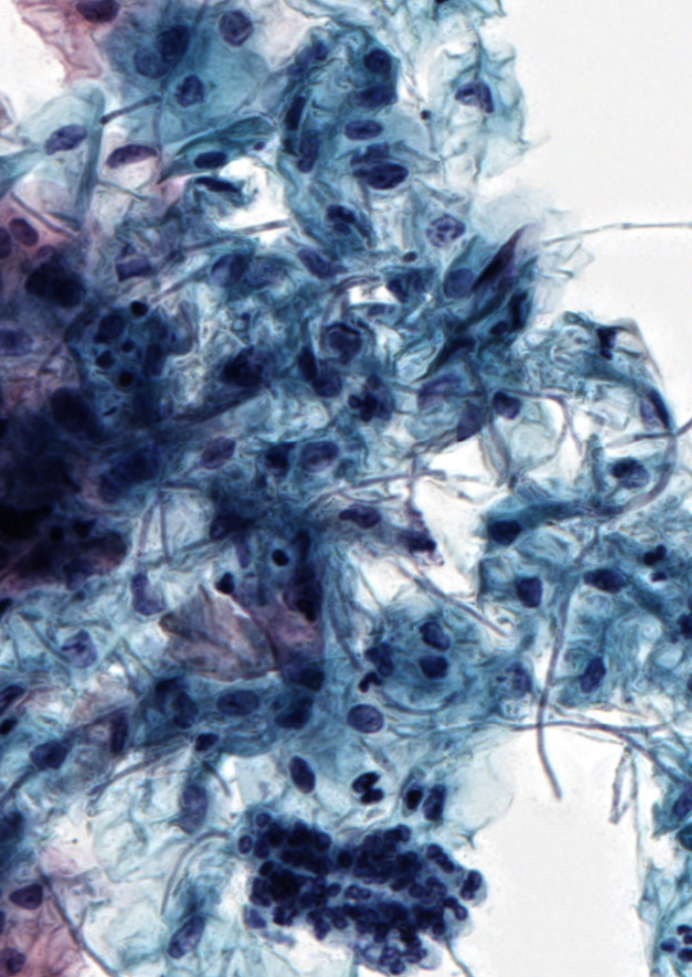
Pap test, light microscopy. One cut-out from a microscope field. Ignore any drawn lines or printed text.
Fungal organisms morphologically consistent with Candida spp.